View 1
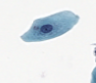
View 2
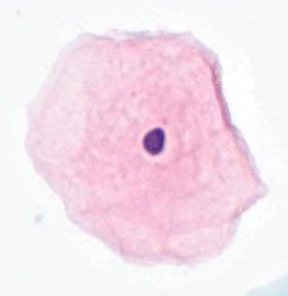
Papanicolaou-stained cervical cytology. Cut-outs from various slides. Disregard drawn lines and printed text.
View 1: squamous metaplasia
View 2: superficial squamous cell(s)